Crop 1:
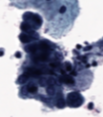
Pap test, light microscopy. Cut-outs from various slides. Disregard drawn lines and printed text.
Seen here: cellular changes consistent with herpes simplex virus (category: organism).
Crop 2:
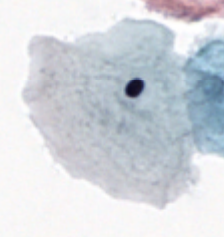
Interpretation: superficial squamous cell(s).
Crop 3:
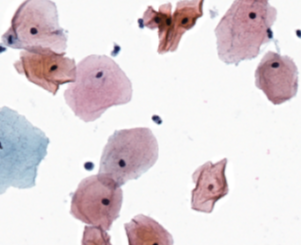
This shows superficial squamous cell(s).
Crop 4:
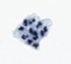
Read as polymorphonuclear neutrophil(s).
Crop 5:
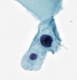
This shows LSIL.